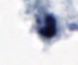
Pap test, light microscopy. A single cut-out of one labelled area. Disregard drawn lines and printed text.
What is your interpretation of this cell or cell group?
This shows polymorphonuclear neutrophil(s).